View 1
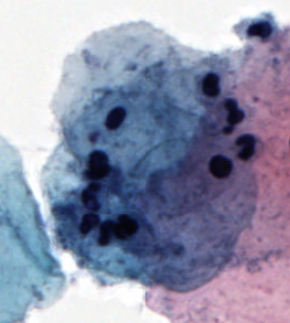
Gynecologic cytology (Pap test).
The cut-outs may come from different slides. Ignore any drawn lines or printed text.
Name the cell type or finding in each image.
The finding here is superficial squamous cell(s).
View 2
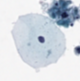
Superficial squamous cell(s).
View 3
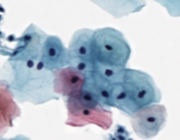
This shows intermediate squamous cell(s).
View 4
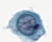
This shows squamous metaplasia.
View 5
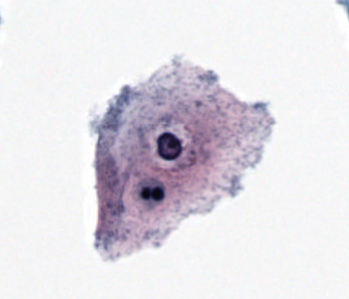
The finding here is squamous cell(s) with a perinuclear halo.
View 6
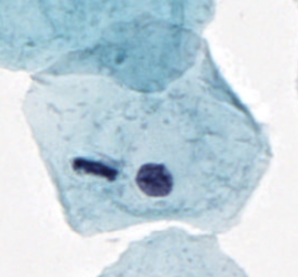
The finding here is intermediate squamous cell(s).